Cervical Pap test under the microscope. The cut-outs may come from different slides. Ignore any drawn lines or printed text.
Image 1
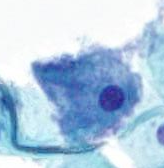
Shift in flora suggestive of bacterial vaginosis. Category: organism.
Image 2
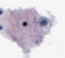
Superficial squamous cell(s). Category: normal cellular component.
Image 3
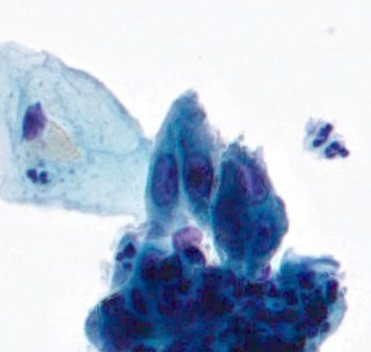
Endocervical cells with repair. Category: non-neoplastic finding.
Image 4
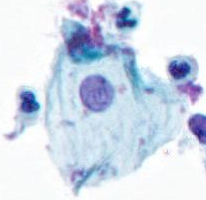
Intermediate squamous cell(s).
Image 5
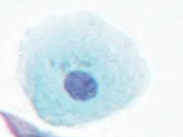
Intermediate squamous cell(s).
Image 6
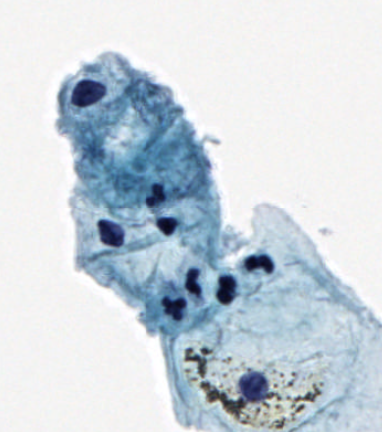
Interpretation: intermediate squamous cell(s).